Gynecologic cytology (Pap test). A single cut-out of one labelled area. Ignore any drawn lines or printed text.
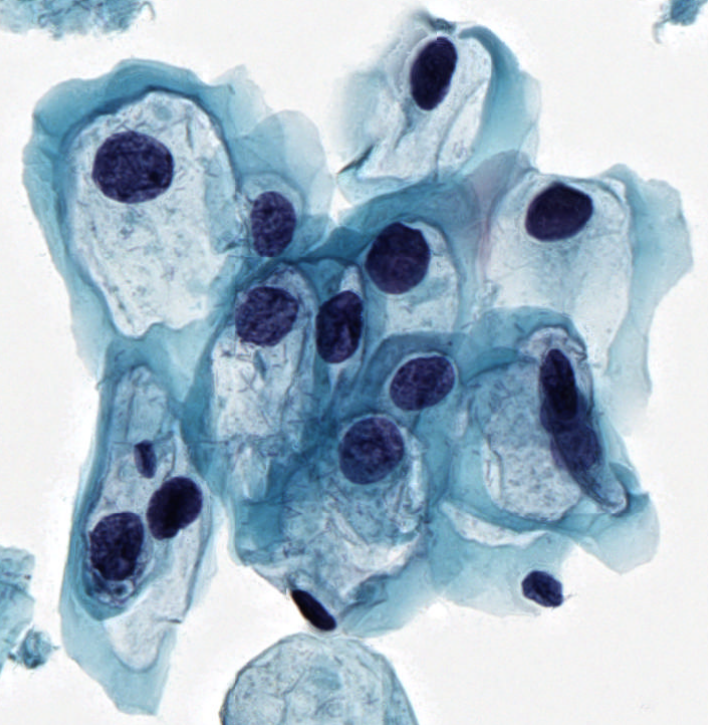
The finding here is LSIL.